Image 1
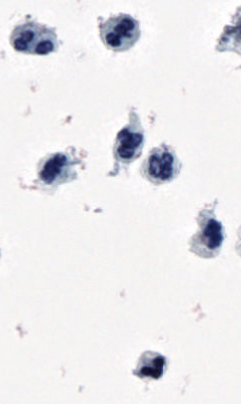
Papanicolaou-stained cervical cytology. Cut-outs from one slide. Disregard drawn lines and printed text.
{"finding": "neutrophil(s)"}
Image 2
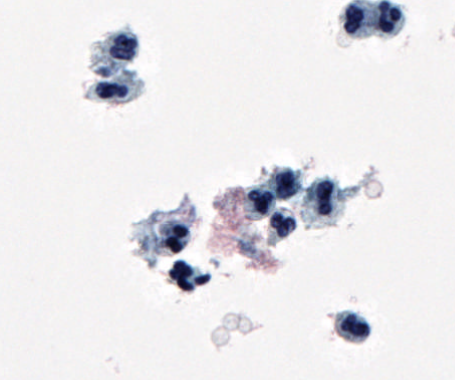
{"finding": "neutrophil(s)"}